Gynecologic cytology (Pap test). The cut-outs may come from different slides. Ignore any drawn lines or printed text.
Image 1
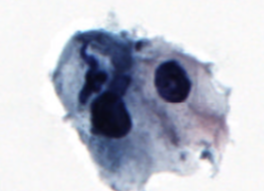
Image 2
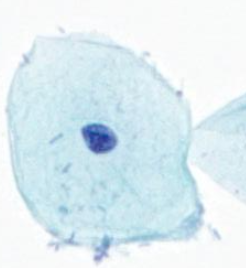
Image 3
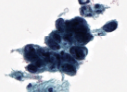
Image 1: atypical squamous cells of undetermined significance (ASC-US)
Image 2: superficial squamous cell(s)
Image 3: HSIL